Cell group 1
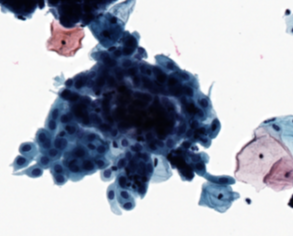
Gynecologic cytology (Pap test).
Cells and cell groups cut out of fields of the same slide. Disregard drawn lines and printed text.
{"finding": "ASC-H", "category": "epithelial cell abnormality, squamous"}
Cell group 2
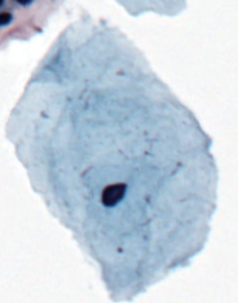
{"finding": "superficial squamous cell(s)", "category": "normal cellular component"}
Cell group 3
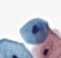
{"finding": "squamous metaplasia", "category": "non-neoplastic finding"}
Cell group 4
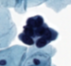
{"finding": "adenocarcinoma in situ", "category": "epithelial cell abnormality, glandular"}